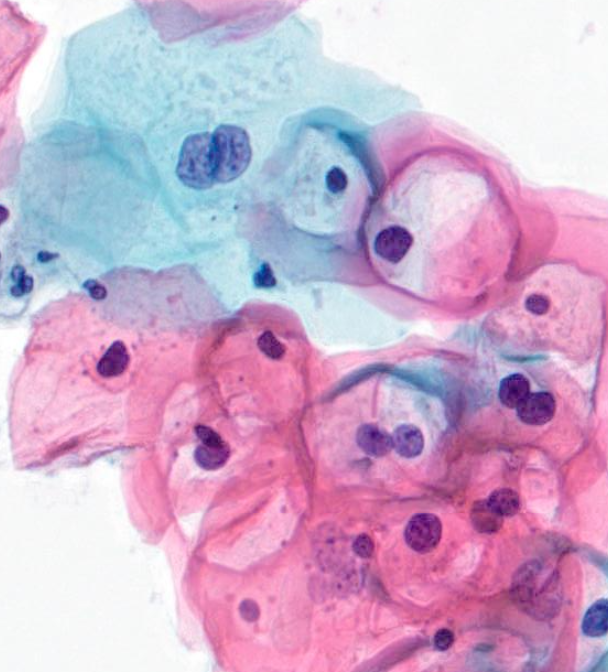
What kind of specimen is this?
Cervical cytology, Papanicolaou stain.
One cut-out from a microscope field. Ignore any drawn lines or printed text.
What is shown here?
LSIL. Category: epithelial cell abnormality, squamous.